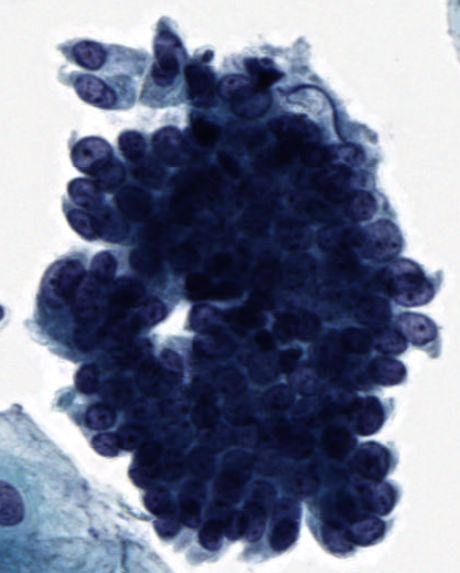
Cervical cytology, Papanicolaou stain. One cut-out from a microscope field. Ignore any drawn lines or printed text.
Seen here: endocervical cell(s) (category: normal cellular component).